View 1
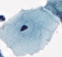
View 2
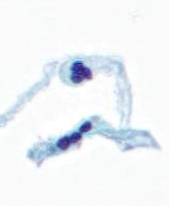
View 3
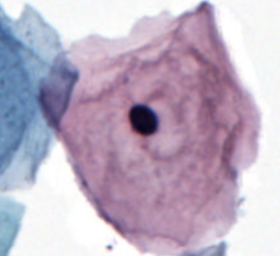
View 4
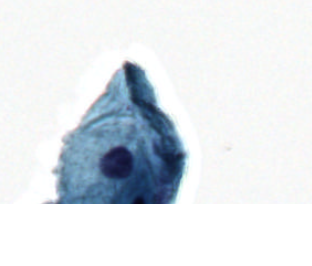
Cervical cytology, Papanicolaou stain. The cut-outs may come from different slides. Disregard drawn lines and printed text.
View 1: intermediate squamous cell(s)
View 2: polymorphonuclear neutrophil(s)
View 3: superficial squamous cell(s)
View 4: squamous metaplasia